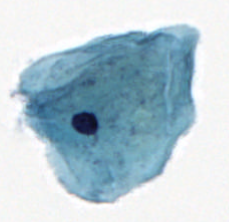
Gynecologic cytology (Pap test).
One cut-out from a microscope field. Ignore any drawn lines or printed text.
Superficial squamous cell(s).